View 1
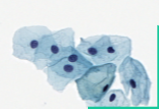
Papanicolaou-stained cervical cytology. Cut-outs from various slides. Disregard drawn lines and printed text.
Seen here: intermediate squamous cell(s) (category: normal cellular component).
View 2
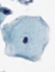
This shows intermediate squamous cell(s).
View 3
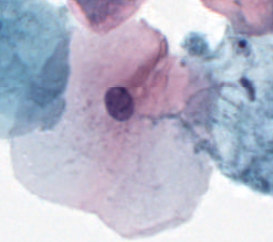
Read as superficial squamous cell(s).
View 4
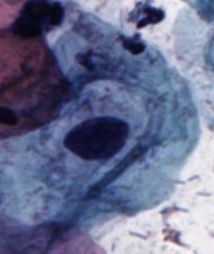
This shows low-grade squamous intraepithelial lesion (LSIL).
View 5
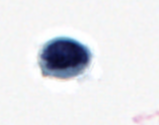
The finding here is HSIL.